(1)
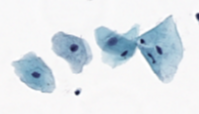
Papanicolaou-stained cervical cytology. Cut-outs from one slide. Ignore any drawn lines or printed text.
{"finding": "intermediate squamous cell(s)", "category": "normal cellular component"}
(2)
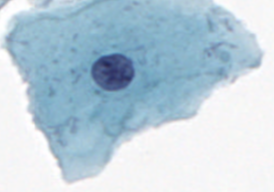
{"finding": "intermediate squamous cell(s)", "category": "normal cellular component"}
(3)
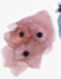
{"finding": "superficial squamous cell(s)", "category": "normal cellular component"}
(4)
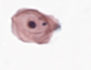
{"finding": "superficial squamous cell(s)", "category": "normal cellular component"}
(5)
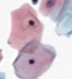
{"finding": "superficial squamous cell(s)", "category": "normal cellular component"}
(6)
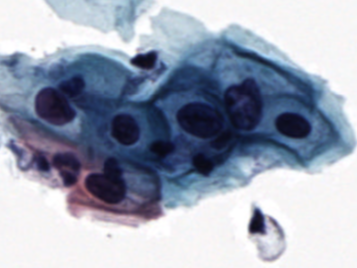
{"finding": "LSIL", "category": "epithelial cell abnormality, squamous"}